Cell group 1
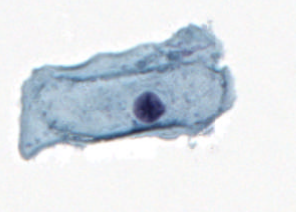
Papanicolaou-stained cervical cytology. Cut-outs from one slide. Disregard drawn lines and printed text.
Seen here: intermediate squamous cell(s) (category: normal cellular component).
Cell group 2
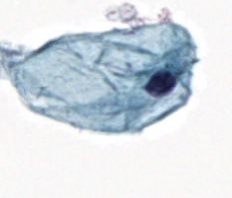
Read as superficial squamous cell(s).
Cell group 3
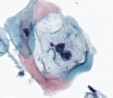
Low-grade squamous intraepithelial lesion (LSIL). Category: epithelial cell abnormality, squamous.